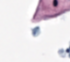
Gynecologic cytology (Pap test).
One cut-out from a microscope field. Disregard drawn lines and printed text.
Trichomonas vaginalis. Category: organism.